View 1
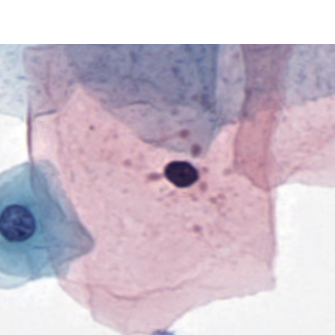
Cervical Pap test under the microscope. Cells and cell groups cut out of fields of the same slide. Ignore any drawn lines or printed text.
Finding: superficial squamous cell(s)
Category: normal cellular component
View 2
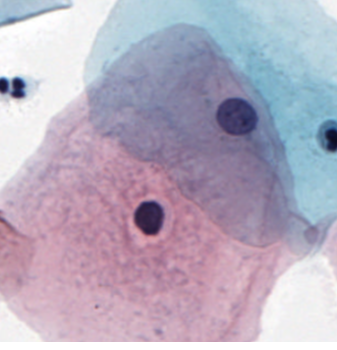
Finding: superficial squamous cell(s)
Category: normal cellular component
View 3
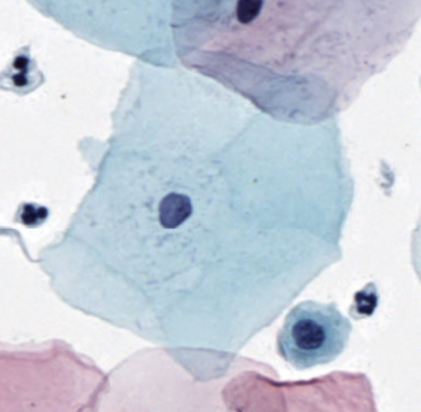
Finding: intermediate squamous cell(s)
Category: normal cellular component
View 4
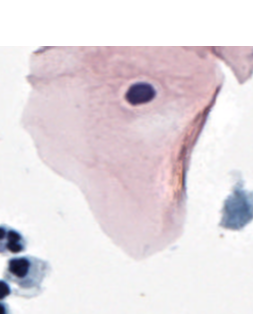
Finding: superficial squamous cell(s)
Category: normal cellular component